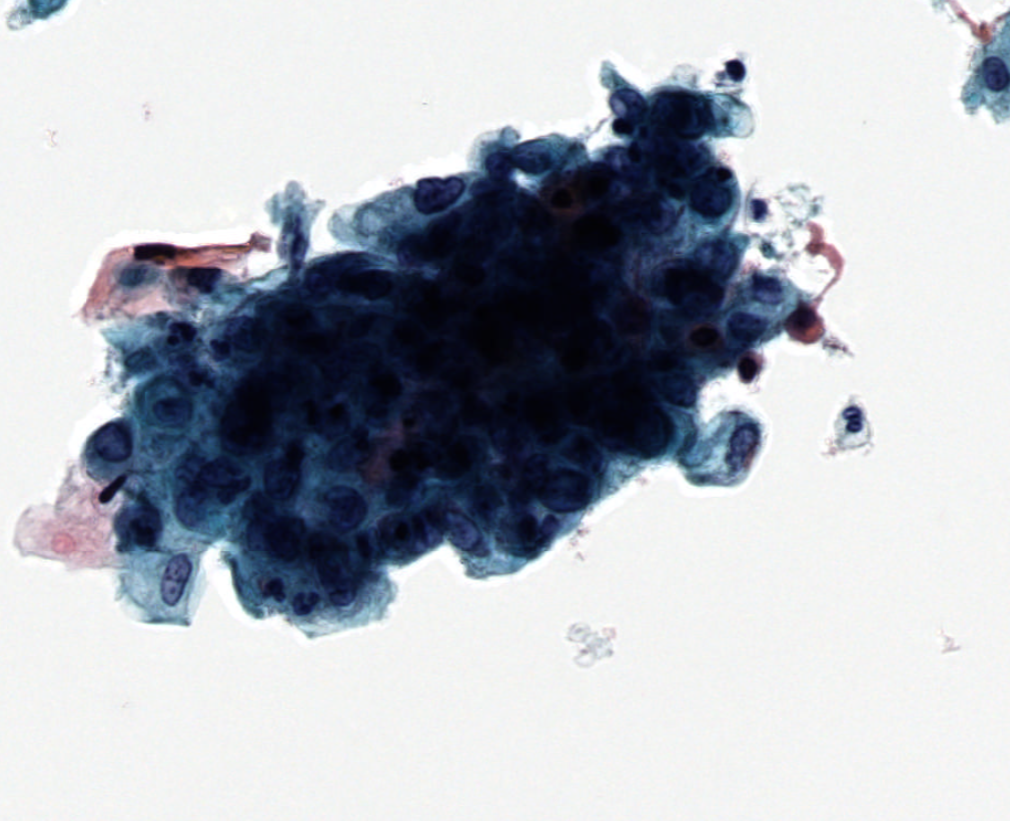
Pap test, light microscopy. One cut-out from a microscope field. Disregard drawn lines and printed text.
Interpretation: HSIL.